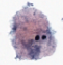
Gynecologic cytology (Pap test).
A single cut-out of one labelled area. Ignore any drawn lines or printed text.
{"finding": "Gardnerella vaginalis", "category": "organism"}